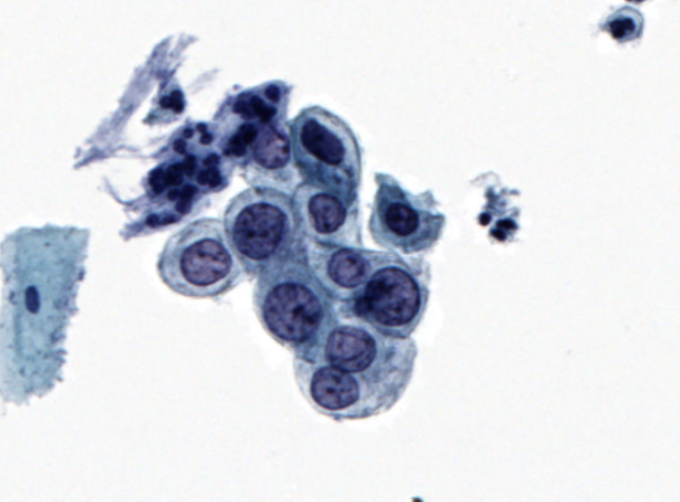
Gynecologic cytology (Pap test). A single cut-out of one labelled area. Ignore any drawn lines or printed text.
Finding: ASC-H
Category: epithelial cell abnormality, squamous